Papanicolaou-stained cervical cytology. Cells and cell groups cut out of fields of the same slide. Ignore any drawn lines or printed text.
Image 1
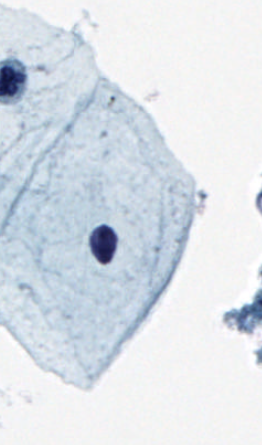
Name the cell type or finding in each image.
Intermediate squamous cell(s).
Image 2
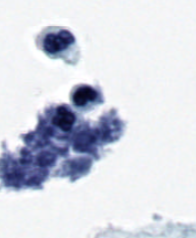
Interpretation: polymorphonuclear neutrophil(s).
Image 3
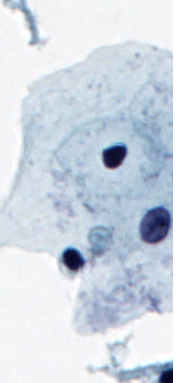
Intermediate squamous cell(s). Category: normal cellular component.
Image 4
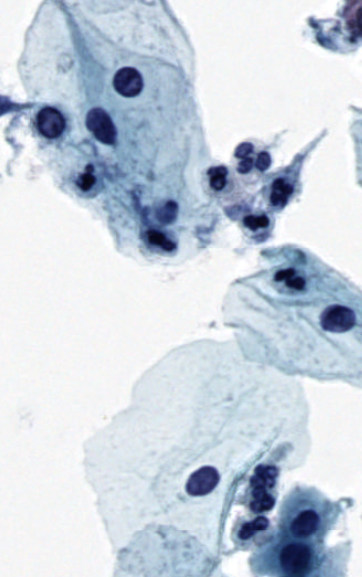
The finding here is intermediate squamous cell(s).
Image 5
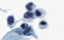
This shows polymorphonuclear neutrophil(s).